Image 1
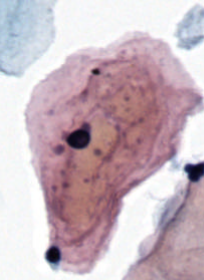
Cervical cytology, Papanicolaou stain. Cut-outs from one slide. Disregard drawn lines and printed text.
Finding: superficial squamous cell(s)
Category: normal cellular component
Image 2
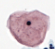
Finding: superficial squamous cell(s)
Category: normal cellular component
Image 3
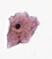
Finding: superficial squamous cell(s)
Category: normal cellular component
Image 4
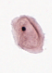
Finding: superficial squamous cell(s)
Category: normal cellular component
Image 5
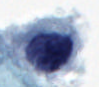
Finding: HSIL
Category: epithelial cell abnormality, squamous
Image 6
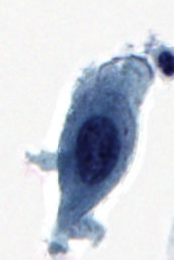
Finding: atypical squamous cells, cannot exclude HSIL (ASC-H)
Category: epithelial cell abnormality, squamous